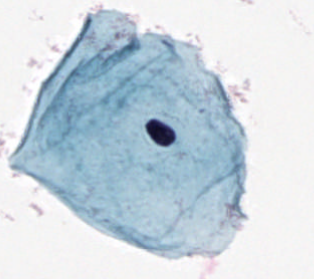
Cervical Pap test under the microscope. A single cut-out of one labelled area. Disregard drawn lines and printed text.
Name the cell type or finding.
Read as intermediate squamous cell(s).